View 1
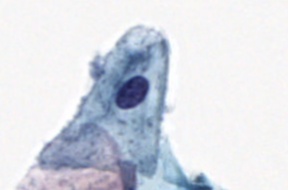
Pap test, light microscopy.
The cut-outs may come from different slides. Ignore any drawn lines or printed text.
Seen here: intermediate squamous cell(s) (category: normal cellular component).
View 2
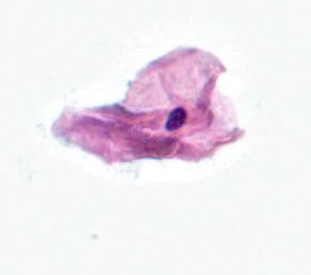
Seen here: superficial squamous cell(s) (category: normal cellular component).